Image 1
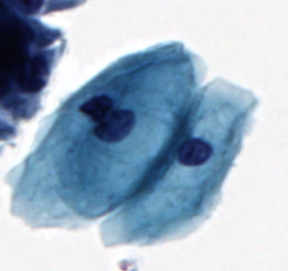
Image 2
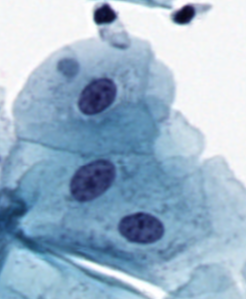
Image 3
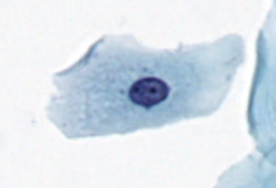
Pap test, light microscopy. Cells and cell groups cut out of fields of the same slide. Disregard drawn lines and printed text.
Image 1: intermediate squamous cell(s)
Image 2: intermediate squamous cell(s)
Image 3: intermediate squamous cell(s)